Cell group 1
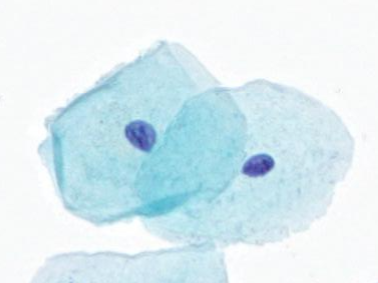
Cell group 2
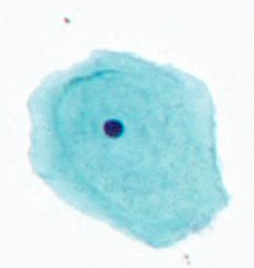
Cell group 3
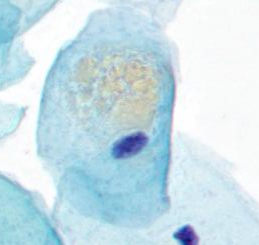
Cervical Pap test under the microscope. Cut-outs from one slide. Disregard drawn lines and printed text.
Cell group 1: intermediate squamous cell(s)
Cell group 2: superficial squamous cell(s)
Cell group 3: intermediate squamous cell(s)